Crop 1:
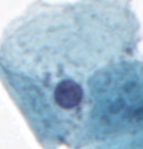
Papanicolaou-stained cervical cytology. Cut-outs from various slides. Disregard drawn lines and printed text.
Seen here: intermediate squamous cell(s) (category: normal cellular component).
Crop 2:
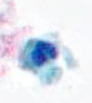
The finding here is polymorphonuclear neutrophil(s).
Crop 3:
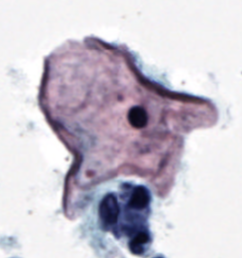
This shows superficial squamous cell(s).
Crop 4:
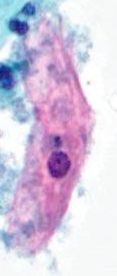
Shift in flora suggestive of bacterial vaginosis.
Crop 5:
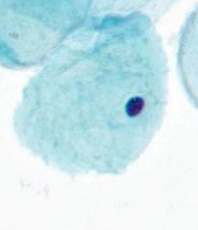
The finding here is superficial squamous cell(s).
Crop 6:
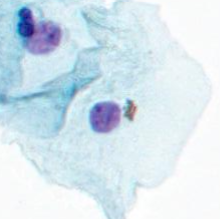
The finding here is intermediate squamous cell(s).
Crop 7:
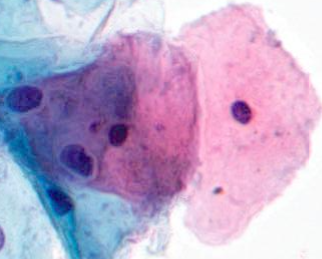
Seen here: superficial squamous cell(s) (category: normal cellular component).
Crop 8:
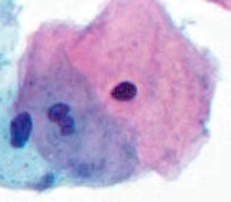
Interpretation: superficial squamous cell(s).